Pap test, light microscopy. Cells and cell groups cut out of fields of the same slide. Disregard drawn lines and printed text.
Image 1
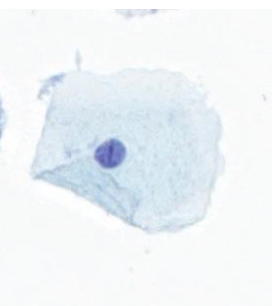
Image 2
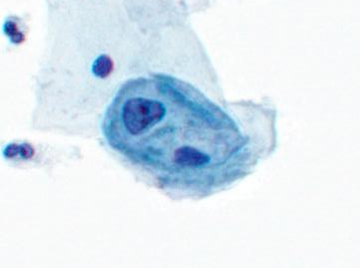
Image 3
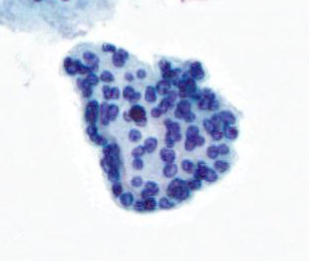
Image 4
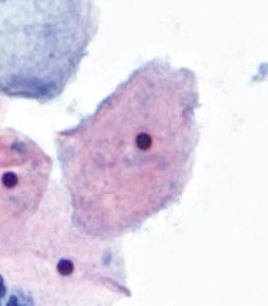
Image 1: intermediate squamous cell(s)
Image 2: LSIL
Image 3: neutrophil(s)
Image 4: superficial squamous cell(s)